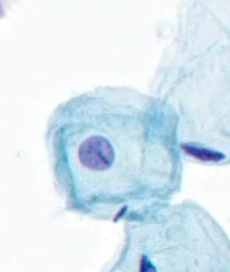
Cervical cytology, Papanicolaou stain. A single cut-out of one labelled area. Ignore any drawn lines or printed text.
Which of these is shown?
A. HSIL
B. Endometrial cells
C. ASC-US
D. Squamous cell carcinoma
C. ASC-US